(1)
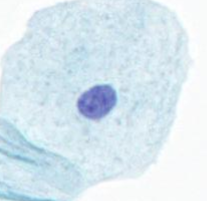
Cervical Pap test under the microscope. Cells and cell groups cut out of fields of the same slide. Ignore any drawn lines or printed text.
Intermediate squamous cell(s). Category: normal cellular component.
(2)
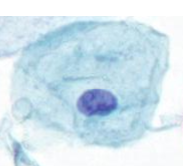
Read as intermediate squamous cell(s).
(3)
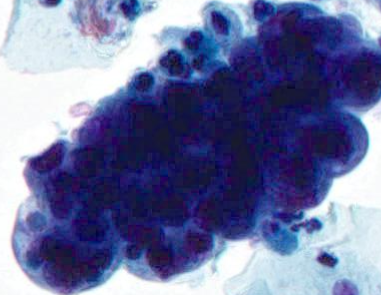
This shows HSIL.
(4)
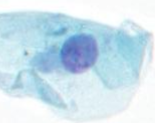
Seen here: intermediate squamous cell(s) (category: normal cellular component).